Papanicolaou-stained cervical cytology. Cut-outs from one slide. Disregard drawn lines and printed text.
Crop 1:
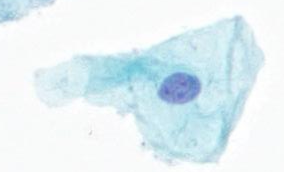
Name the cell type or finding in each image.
Intermediate squamous cell(s). Category: normal cellular component.
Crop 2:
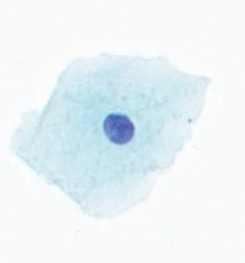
Seen here: intermediate squamous cell(s) (category: normal cellular component).